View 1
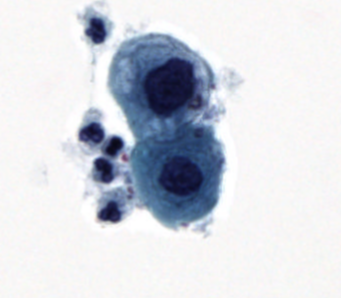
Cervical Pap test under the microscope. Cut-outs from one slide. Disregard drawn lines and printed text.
Interpretation: atypical squamous cells, cannot exclude HSIL (ASC-H).
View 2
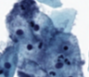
Seen here: Gardnerella vaginalis (shift in flora suggestive of bacterial vaginosis) (category: organism).
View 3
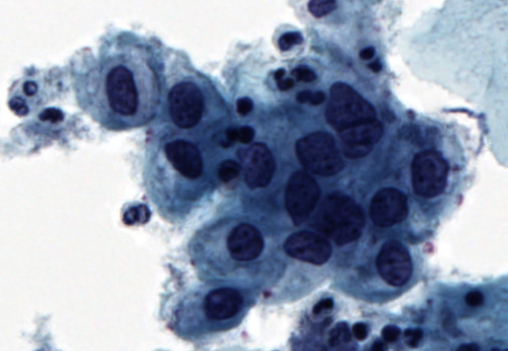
Seen here: high-grade squamous intraepithelial lesion (HSIL) (category: epithelial cell abnormality, squamous).
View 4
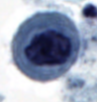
The finding here is atypical squamous cells, cannot exclude HSIL (ASC-H).
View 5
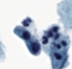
Seen here: atypical squamous cells, cannot exclude HSIL (ASC-H) (category: epithelial cell abnormality, squamous).
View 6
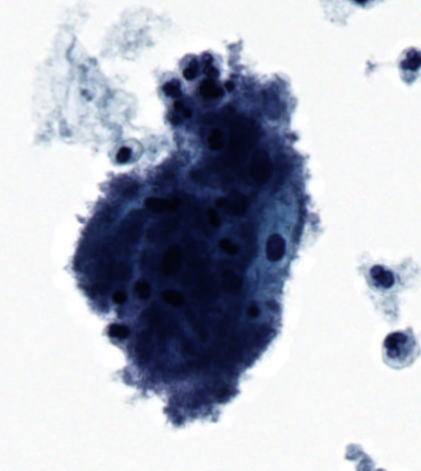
Gardnerella vaginalis (shift in flora suggestive of bacterial vaginosis). Category: organism.
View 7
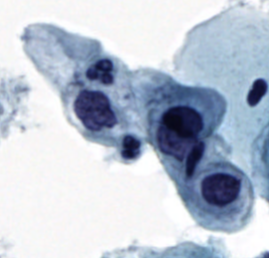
This shows atypical squamous cells, cannot exclude HSIL (ASC-H).
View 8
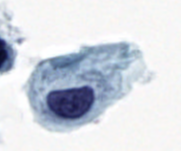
Seen here: atypical squamous cells, cannot exclude HSIL (ASC-H) (category: epithelial cell abnormality, squamous).